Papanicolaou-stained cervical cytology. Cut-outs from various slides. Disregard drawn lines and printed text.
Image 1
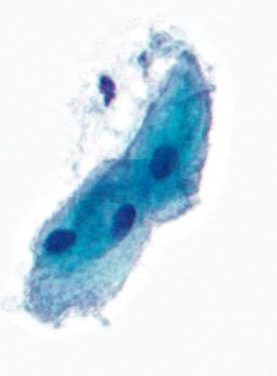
Finding: intermediate squamous cell(s)
Category: normal cellular component
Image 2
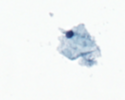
Finding: Gardnerella vaginalis (shift in flora suggestive of bacterial vaginosis)
Category: organism
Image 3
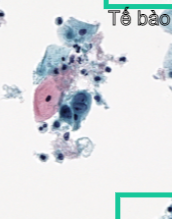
Finding: cellular changes consistent with herpes simplex virus
Category: organism
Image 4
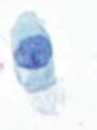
Finding: tubal metaplasia
Category: non-neoplastic finding
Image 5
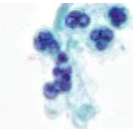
Finding: neutrophil(s)